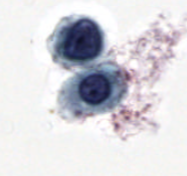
Cervical cytology, Papanicolaou stain.
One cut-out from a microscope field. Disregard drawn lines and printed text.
Read as atypical squamous cells, cannot exclude HSIL (ASC-H).